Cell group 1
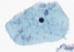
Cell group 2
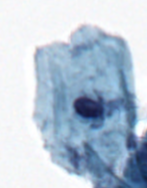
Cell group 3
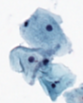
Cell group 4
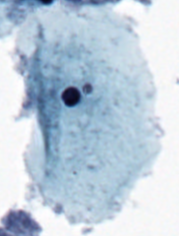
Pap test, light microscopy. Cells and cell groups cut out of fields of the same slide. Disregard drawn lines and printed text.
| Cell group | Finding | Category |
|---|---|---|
| 1 | superficial squamous cell(s) | normal cellular component |
| 2 | intermediate squamous cell(s) | normal cellular component |
| 3 | intermediate squamous cell(s) | normal cellular component |
| 4 | superficial squamous cell(s) | normal cellular component |